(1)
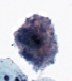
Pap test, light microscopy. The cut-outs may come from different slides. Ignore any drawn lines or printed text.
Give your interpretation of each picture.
The finding here is shift in flora suggestive of bacterial vaginosis.
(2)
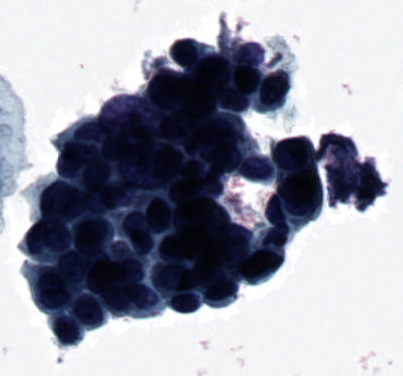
Seen here: atypical glandular cells, NOS (category: epithelial cell abnormality, glandular).
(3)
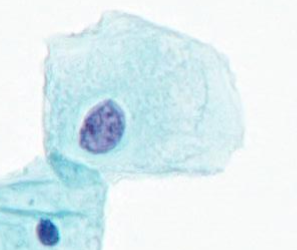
Squamous cell(s) with repair. Category: non-neoplastic finding.
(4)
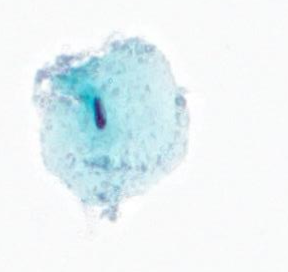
This shows superficial squamous cell(s).
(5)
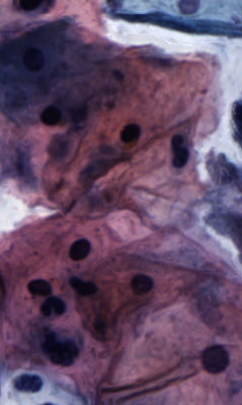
This shows superficial squamous cell(s).
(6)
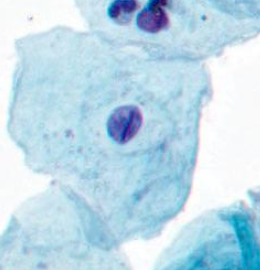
Intermediate squamous cell(s). Category: normal cellular component.